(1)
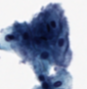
Pap test, light microscopy.
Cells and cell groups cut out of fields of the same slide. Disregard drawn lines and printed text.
The finding here is Gardnerella vaginalis.
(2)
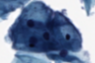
Interpretation: Gardnerella vaginalis.
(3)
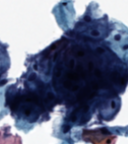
Seen here: Gardnerella vaginalis (category: organism).
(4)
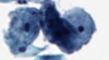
This shows Gardnerella vaginalis.
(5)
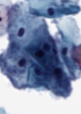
Gardnerella vaginalis.
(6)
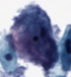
Interpretation: Gardnerella vaginalis.
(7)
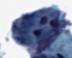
Gardnerella vaginalis.
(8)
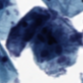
Seen here: Gardnerella vaginalis (category: organism).